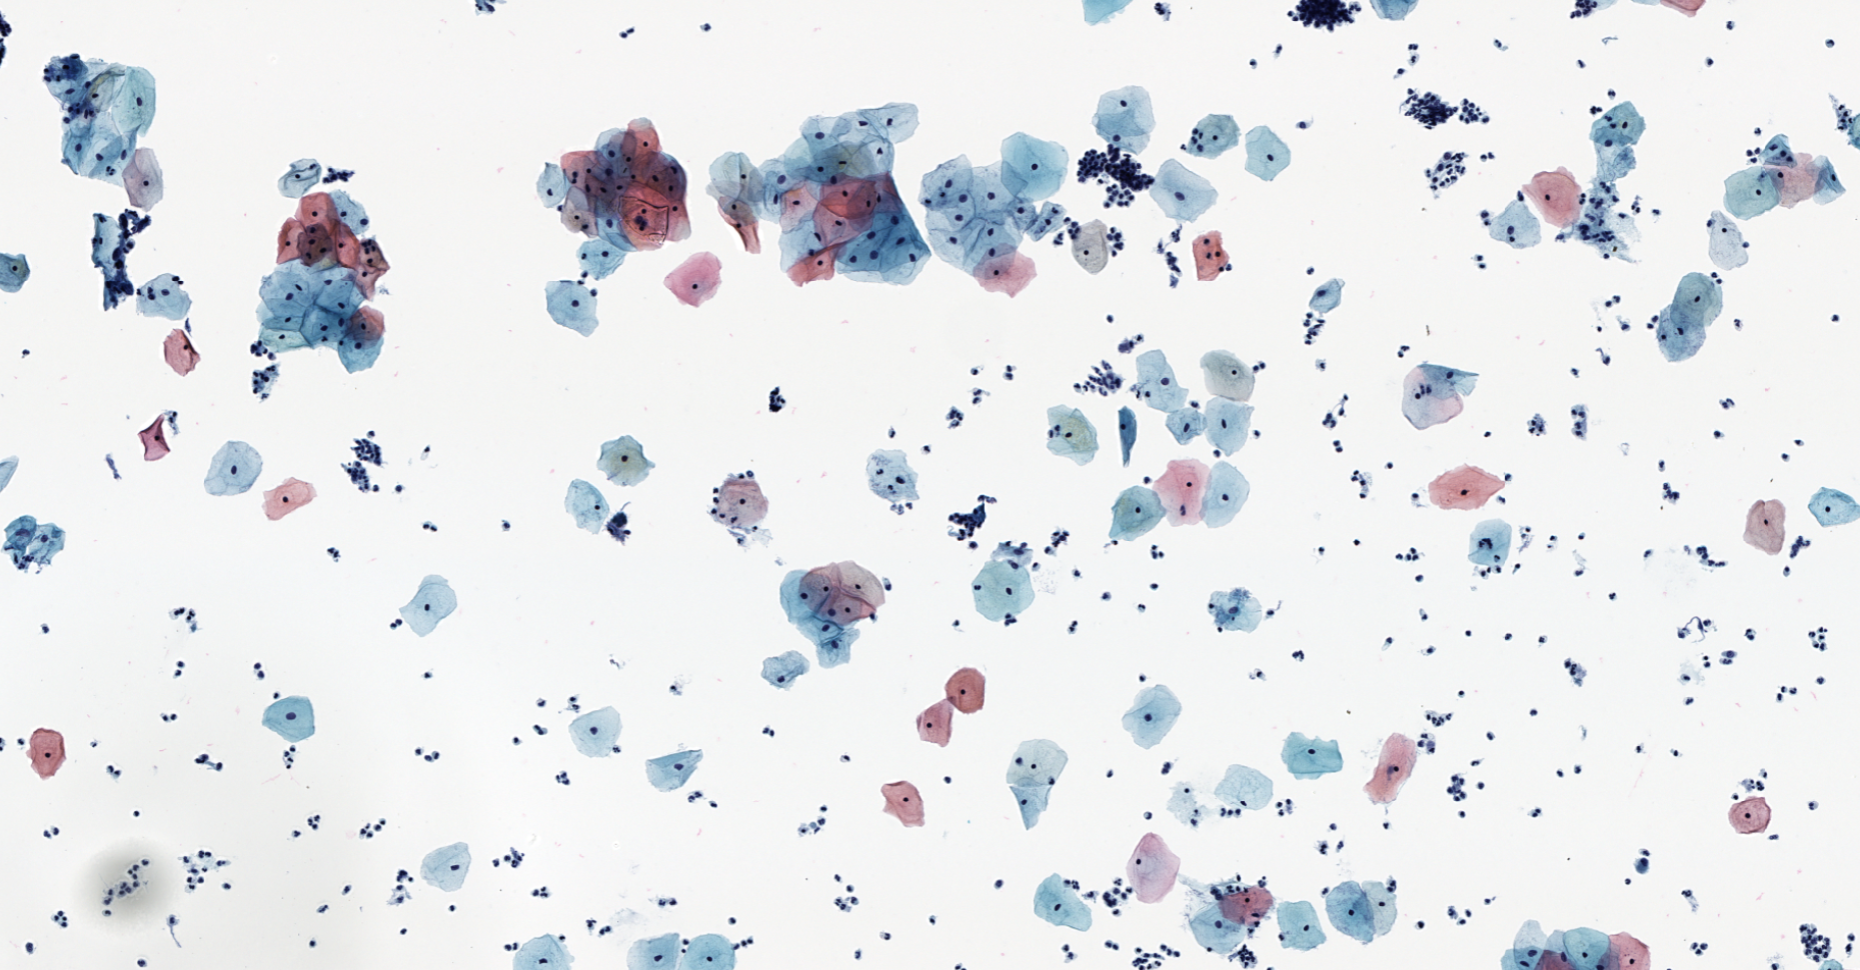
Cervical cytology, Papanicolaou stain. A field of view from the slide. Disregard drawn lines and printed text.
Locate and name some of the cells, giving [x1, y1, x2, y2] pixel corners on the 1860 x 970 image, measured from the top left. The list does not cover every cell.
Intermediate squamous cell(s) at [835, 418, 955, 534]